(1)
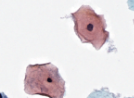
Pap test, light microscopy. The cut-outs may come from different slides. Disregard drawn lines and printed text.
{"finding": "superficial squamous cell(s)", "category": "normal cellular component"}
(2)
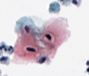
{"finding": "superficial squamous cell(s)", "category": "normal cellular component"}
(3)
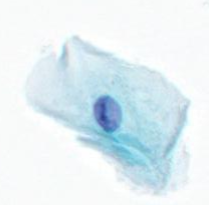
{"finding": "intermediate squamous cell(s)", "category": "normal cellular component"}